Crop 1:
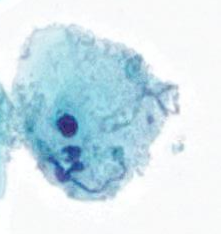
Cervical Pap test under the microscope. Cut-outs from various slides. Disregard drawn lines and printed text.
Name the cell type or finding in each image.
The finding here is superficial squamous cell(s).
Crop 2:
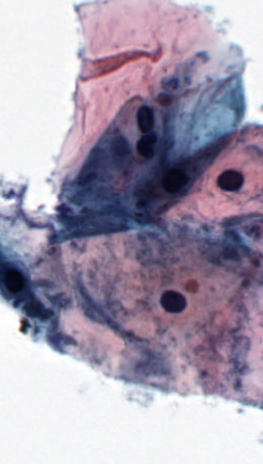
This shows superficial squamous cell(s).
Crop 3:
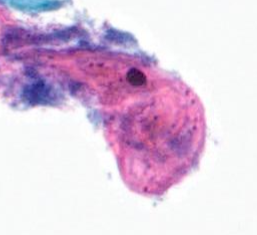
This shows Gardnerella vaginalis.
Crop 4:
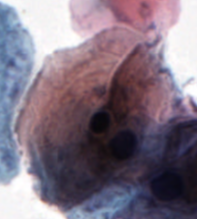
The finding here is superficial squamous cell(s).